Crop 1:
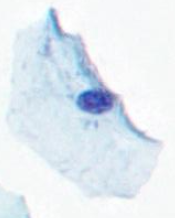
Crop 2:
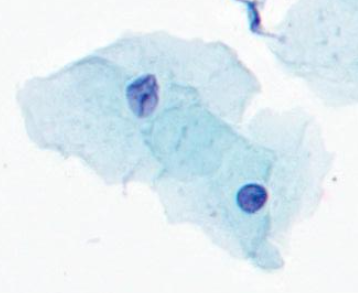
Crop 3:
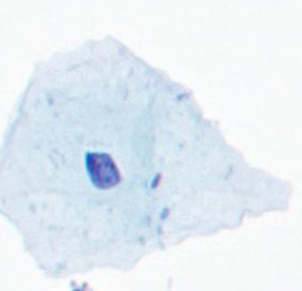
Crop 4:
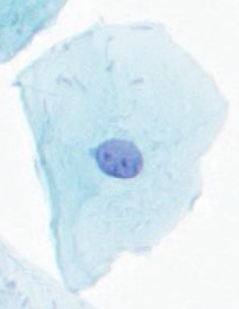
Papanicolaou-stained cervical cytology.
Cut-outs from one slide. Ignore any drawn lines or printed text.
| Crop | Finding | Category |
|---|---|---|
| 1 | intermediate squamous cell(s) | normal cellular component |
| 2 | intermediate squamous cell(s) | normal cellular component |
| 3 | intermediate squamous cell(s) | normal cellular component |
| 4 | intermediate squamous cell(s) | normal cellular component |